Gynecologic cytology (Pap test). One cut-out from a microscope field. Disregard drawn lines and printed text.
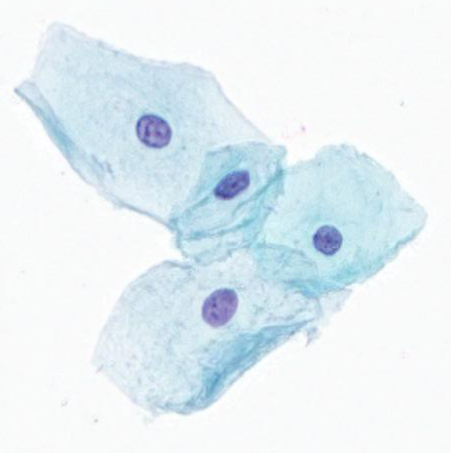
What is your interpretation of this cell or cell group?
Intermediate squamous cell(s).